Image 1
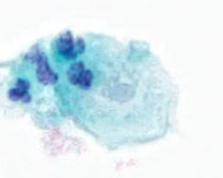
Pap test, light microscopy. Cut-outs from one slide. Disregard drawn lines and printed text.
Finding: intermediate squamous cell(s)
Category: normal cellular component
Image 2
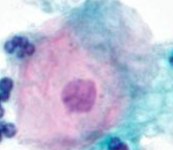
Finding: intermediate squamous cell(s)
Category: normal cellular component
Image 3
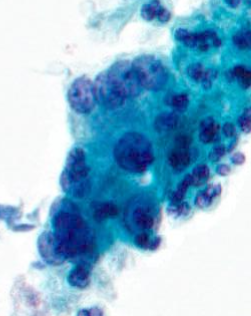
Finding: endocervical cells with repair
Category: non-neoplastic finding